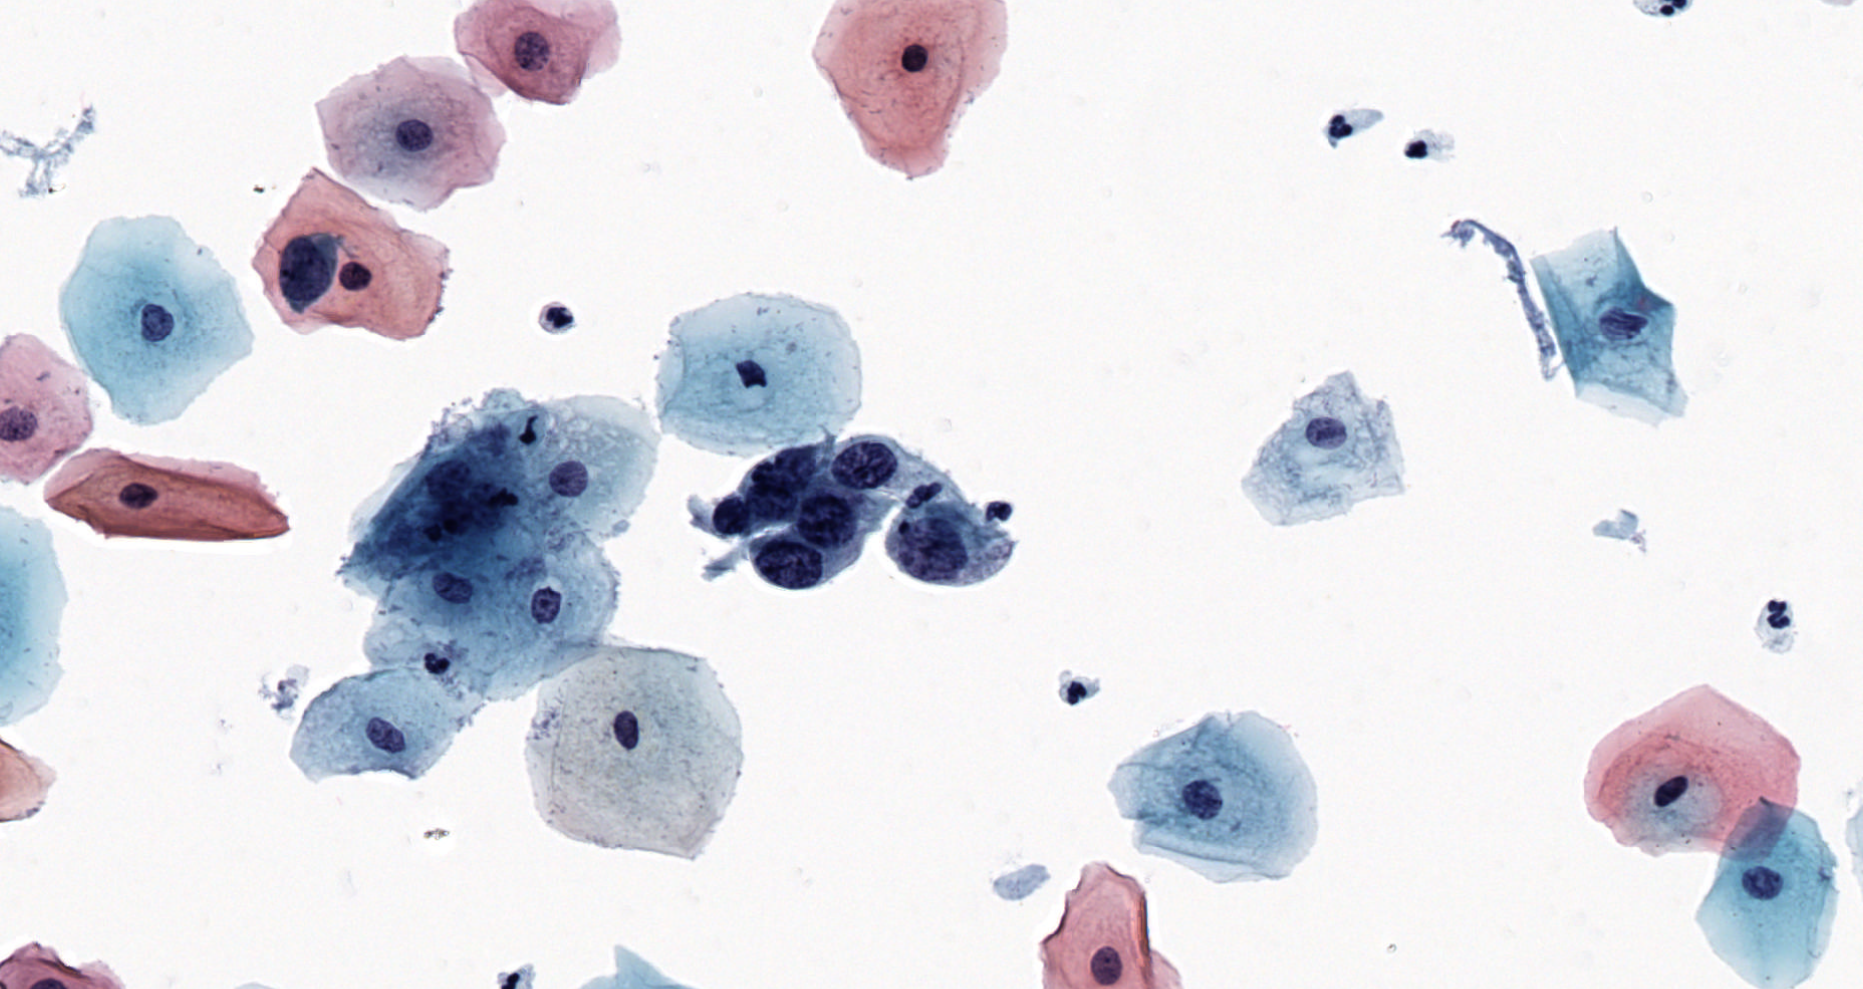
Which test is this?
Cervical cytology, Papanicolaou stain.
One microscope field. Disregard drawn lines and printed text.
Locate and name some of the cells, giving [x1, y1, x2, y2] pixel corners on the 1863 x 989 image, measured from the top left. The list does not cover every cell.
- [496, 621, 780, 874]: superficial squamous cell(s)
- [664, 399, 1080, 658]: HSIL
- [691, 415, 1044, 605]: HSIL
- [1572, 621, 1832, 872]: superficial squamous cell(s)